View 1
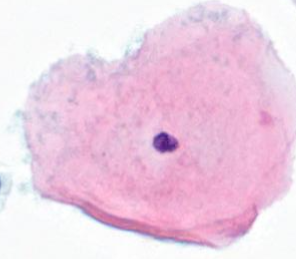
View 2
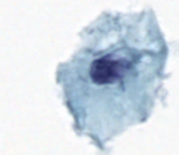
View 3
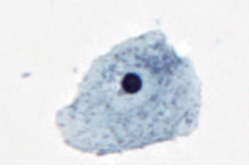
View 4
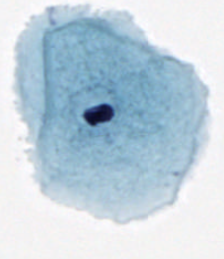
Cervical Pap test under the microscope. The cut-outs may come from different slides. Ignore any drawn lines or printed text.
View 1: superficial squamous cell(s)
View 2: intermediate squamous cell(s)
View 3: superficial squamous cell(s)
View 4: intermediate squamous cell(s)